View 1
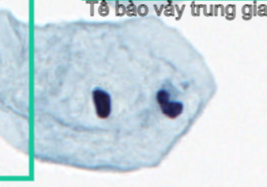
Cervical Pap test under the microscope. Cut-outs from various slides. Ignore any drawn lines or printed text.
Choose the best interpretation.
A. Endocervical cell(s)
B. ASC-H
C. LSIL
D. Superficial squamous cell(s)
D. Superficial squamous cell(s)
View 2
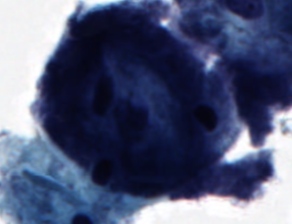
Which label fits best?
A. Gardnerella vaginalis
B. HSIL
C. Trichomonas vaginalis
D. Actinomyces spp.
A. Gardnerella vaginalis
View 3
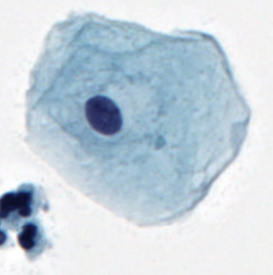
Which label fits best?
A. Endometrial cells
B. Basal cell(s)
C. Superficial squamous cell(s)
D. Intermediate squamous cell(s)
D. Intermediate squamous cell(s)